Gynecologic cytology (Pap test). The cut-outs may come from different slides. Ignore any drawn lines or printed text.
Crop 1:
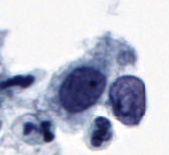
Finding: high-grade squamous intraepithelial lesion (HSIL)
Category: epithelial cell abnormality, squamous
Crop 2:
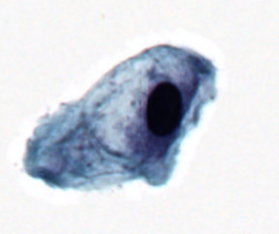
Finding: low-grade squamous intraepithelial lesion (LSIL)
Category: epithelial cell abnormality, squamous